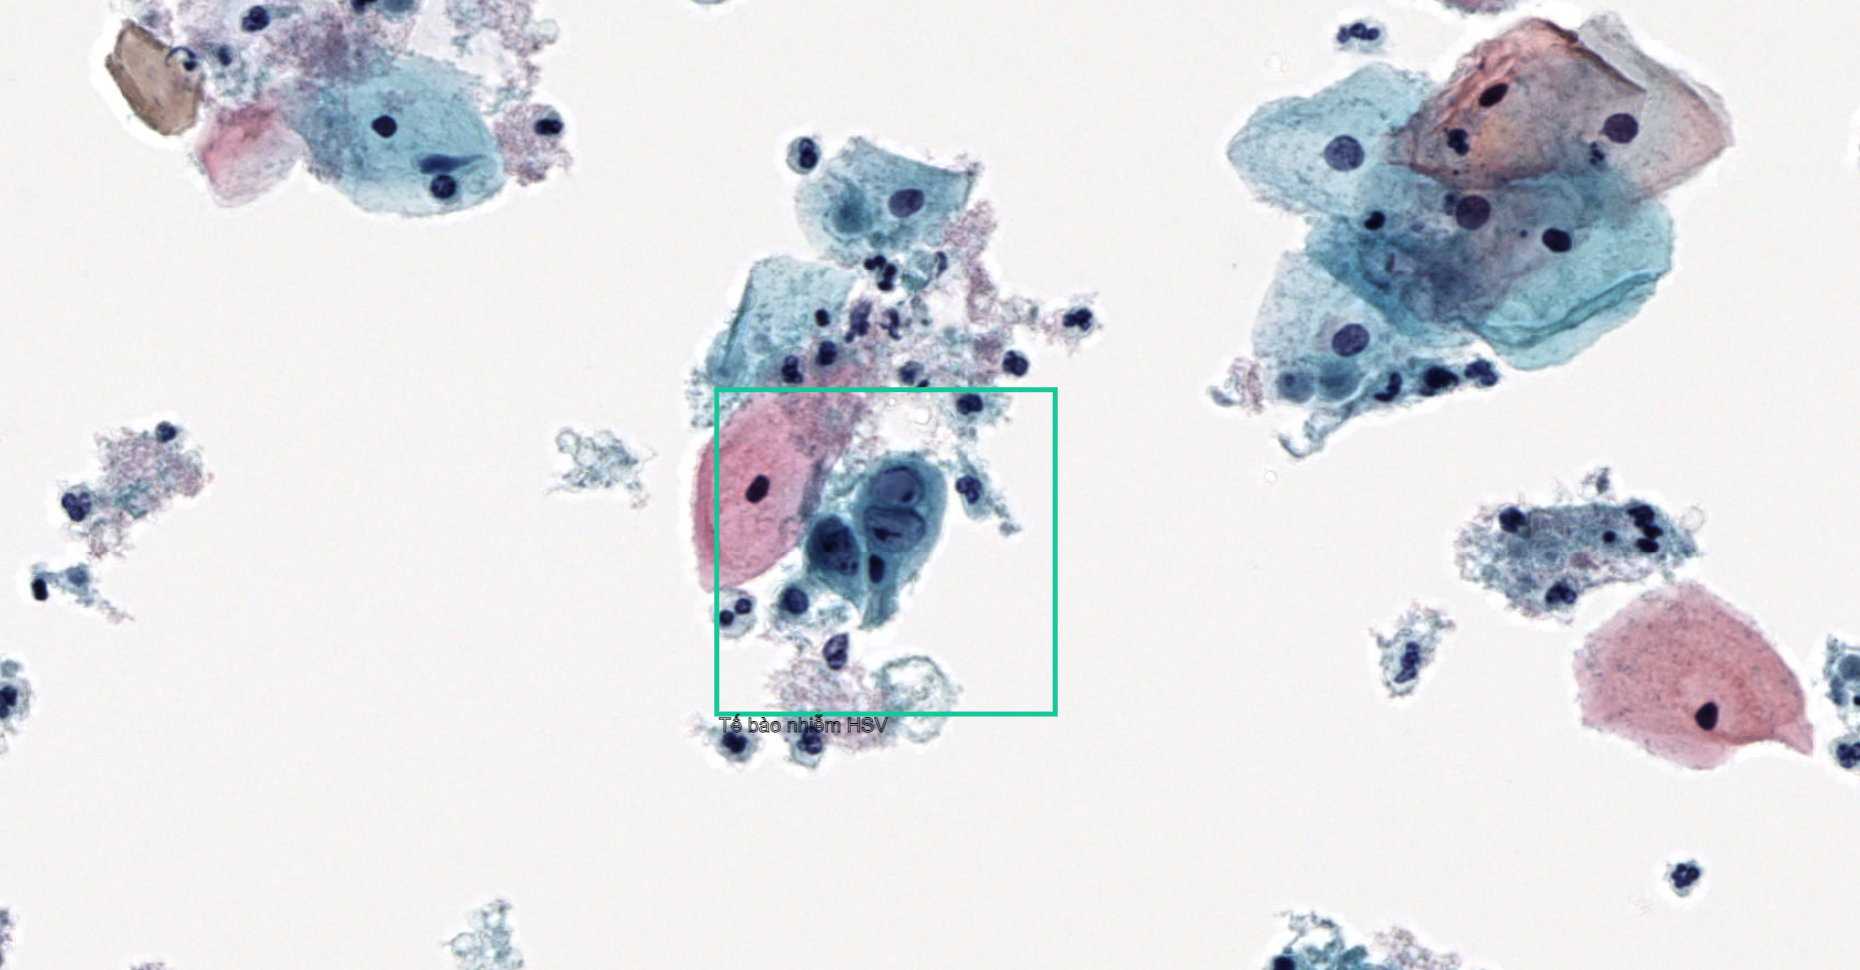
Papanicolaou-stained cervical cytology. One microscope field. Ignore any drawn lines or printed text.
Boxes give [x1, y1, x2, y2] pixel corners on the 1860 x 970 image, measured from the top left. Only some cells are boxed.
- [647, 682, 902, 847]: neutrophil(s)
- [740, 405, 1023, 673]: cell(s) infected with herpes simplex virus (HSV)
- [1539, 550, 1860, 859]: superficial squamous cell(s)